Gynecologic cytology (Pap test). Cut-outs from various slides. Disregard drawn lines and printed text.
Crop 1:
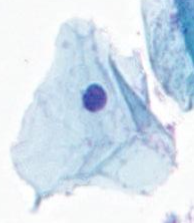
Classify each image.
This shows intermediate squamous cell(s).
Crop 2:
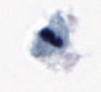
The finding here is polymorphonuclear neutrophil(s).
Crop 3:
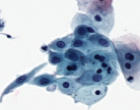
This shows squamous metaplasia.
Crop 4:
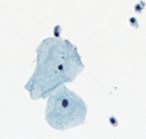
Superficial squamous cell(s).
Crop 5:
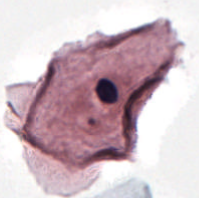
Seen here: superficial squamous cell(s) (category: normal cellular component).
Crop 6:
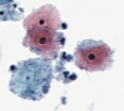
This shows Gardnerella vaginalis.